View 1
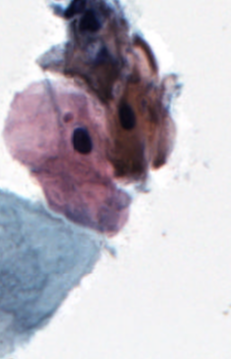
Cervical Pap test under the microscope.
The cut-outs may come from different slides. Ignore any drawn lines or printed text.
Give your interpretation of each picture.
Read as superficial squamous cell(s).
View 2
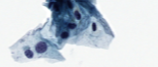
Seen here: intermediate squamous cell(s) (category: normal cellular component).
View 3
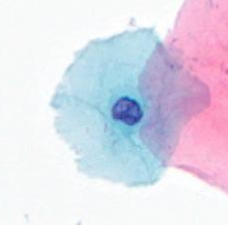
The finding here is intermediate squamous cell(s).
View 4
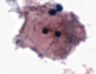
Seen here: Gardnerella vaginalis (category: organism).